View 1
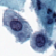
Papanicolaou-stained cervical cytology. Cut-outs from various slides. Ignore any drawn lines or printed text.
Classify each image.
Atypical squamous cells, cannot exclude HSIL (ASC-H). Category: epithelial cell abnormality, squamous.
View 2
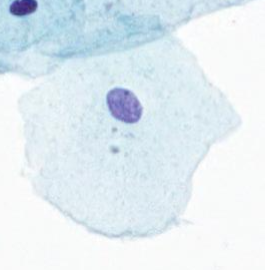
The finding here is intermediate squamous cell(s).
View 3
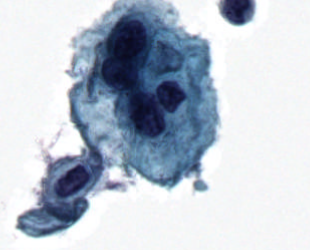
Low-grade squamous intraepithelial lesion (LSIL). Category: epithelial cell abnormality, squamous.